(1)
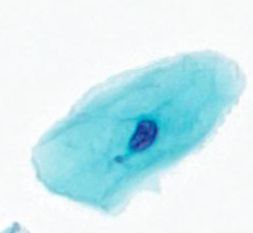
Gynecologic cytology (Pap test).
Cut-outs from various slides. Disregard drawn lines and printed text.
{"finding": "intermediate squamous cell(s)", "category": "normal cellular component"}
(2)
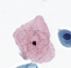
{"finding": "superficial squamous cell(s)", "category": "normal cellular component"}
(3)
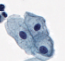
{"finding": "ASC-US", "category": "epithelial cell abnormality, squamous"}